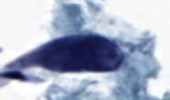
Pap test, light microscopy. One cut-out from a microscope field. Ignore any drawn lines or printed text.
{"finding": "ASC-H", "category": "epithelial cell abnormality, squamous"}